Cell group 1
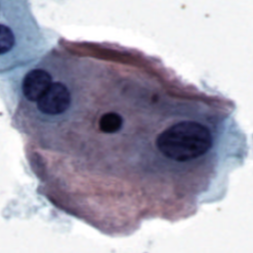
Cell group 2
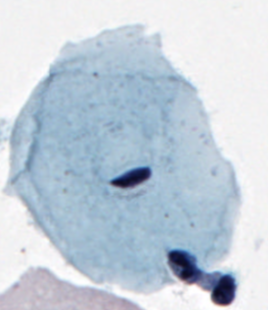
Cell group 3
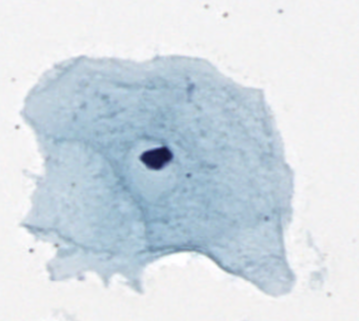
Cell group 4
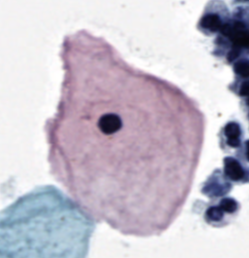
Gynecologic cytology (Pap test).
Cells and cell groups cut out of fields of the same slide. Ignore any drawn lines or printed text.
Cell group 1: superficial squamous cell(s)
Cell group 2: superficial squamous cell(s)
Cell group 3: superficial squamous cell(s)
Cell group 4: superficial squamous cell(s)